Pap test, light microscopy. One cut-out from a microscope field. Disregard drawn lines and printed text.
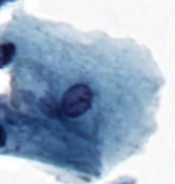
Seen here: intermediate squamous cell(s) (category: normal cellular component).